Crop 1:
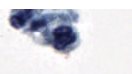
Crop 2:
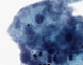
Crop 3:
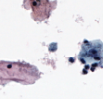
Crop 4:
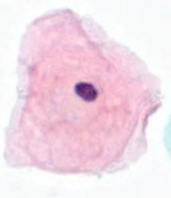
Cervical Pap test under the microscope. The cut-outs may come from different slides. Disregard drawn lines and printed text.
Crop 1: polymorphonuclear neutrophil(s)
Crop 2: Gardnerella vaginalis
Crop 3: Trichomonas vaginalis
Crop 4: superficial squamous cell(s)